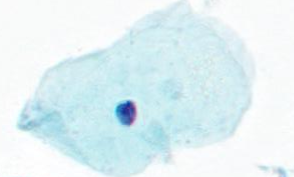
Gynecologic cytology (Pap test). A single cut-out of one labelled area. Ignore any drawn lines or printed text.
Interpretation: intermediate squamous cell(s).